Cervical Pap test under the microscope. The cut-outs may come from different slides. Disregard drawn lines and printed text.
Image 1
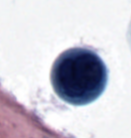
ASC-H.
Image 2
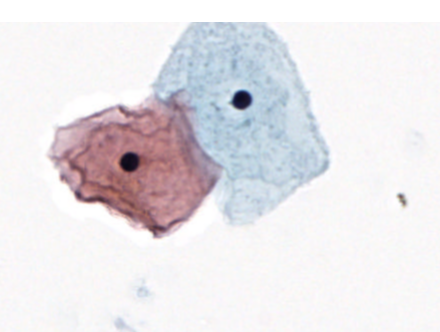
Interpretation: superficial squamous cell(s).
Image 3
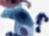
Squamous metaplasia. Category: non-neoplastic finding.
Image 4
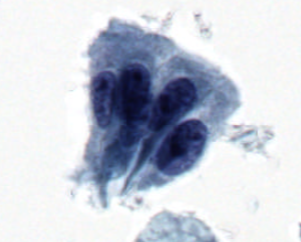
This shows atypical endocervical cells, not otherwise specified.